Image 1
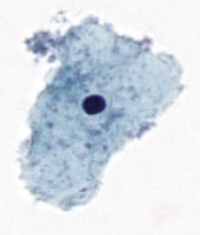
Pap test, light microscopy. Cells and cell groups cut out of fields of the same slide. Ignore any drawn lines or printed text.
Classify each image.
Intermediate squamous cell(s).
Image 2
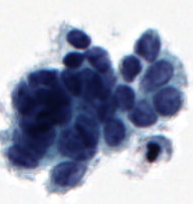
Read as HSIL.
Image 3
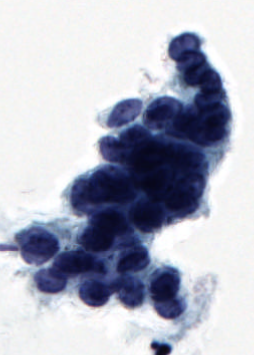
Read as HSIL.
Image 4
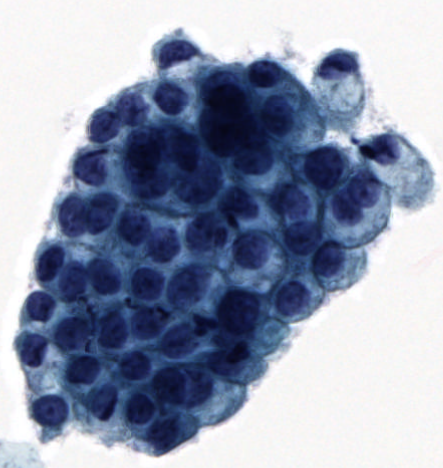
Seen here: endocervical glandular cell(s) (category: normal cellular component).
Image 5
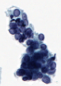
HSIL. Category: epithelial cell abnormality, squamous.
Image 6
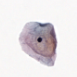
Read as superficial squamous cell(s).
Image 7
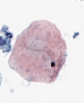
Read as superficial squamous cell(s).
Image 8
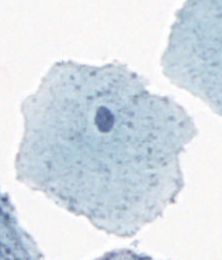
Seen here: intermediate squamous cell(s) (category: normal cellular component).